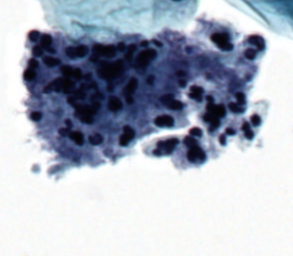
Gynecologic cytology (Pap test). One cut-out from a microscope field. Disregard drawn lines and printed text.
This shows neutrophil(s).